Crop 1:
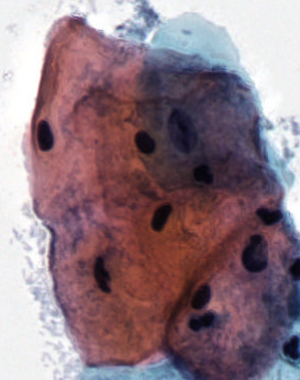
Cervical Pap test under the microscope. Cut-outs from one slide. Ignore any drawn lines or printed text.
Superficial squamous cell(s). Category: normal cellular component.
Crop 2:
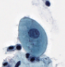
Interpretation: parabasal cell(s).
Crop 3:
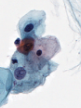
Read as ASC-US.